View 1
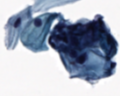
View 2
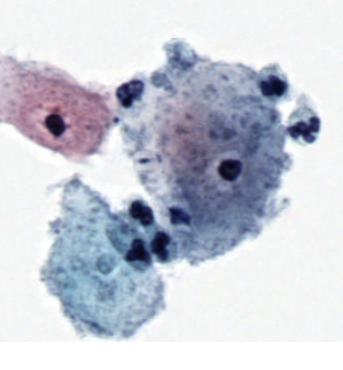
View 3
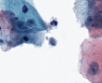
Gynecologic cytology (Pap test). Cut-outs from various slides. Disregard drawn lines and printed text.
View 1: squamous metaplasia
View 2: shift in flora suggestive of bacterial vaginosis
View 3: Trichomonas vaginalis